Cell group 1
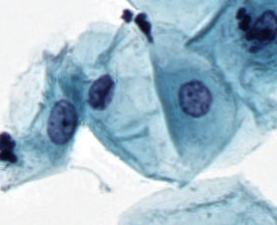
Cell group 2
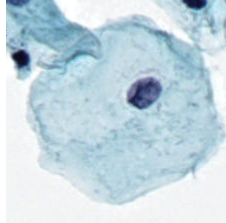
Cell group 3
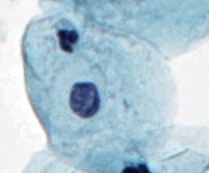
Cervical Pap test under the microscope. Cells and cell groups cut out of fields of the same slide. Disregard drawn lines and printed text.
Cell group 1: intermediate squamous cell(s)
Cell group 2: intermediate squamous cell(s)
Cell group 3: intermediate squamous cell(s)